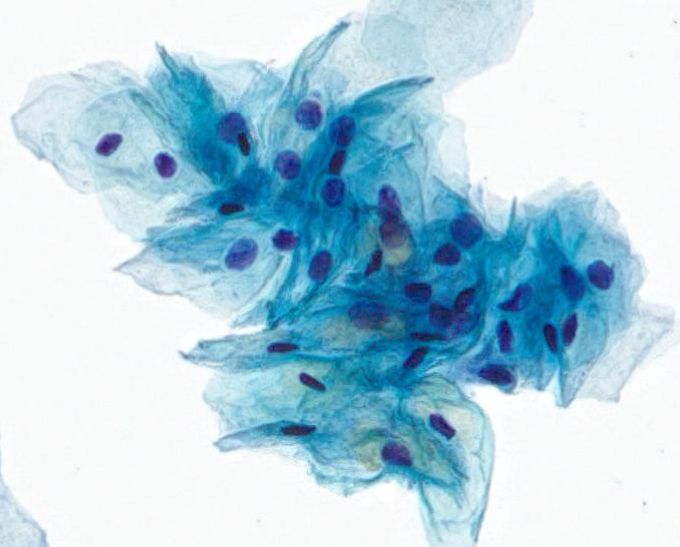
Cervical Pap test under the microscope.
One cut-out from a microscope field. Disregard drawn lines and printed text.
{"finding": "Candida spp.", "category": "organism"}